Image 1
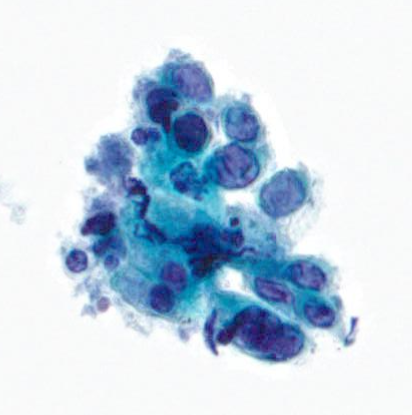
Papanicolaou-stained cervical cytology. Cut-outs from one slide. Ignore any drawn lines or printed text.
{"finding": "HSV-infected cell(s)", "category": "organism"}
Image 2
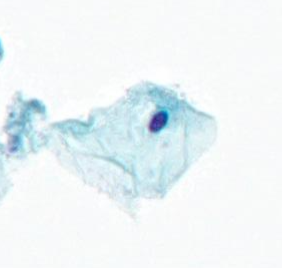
{"finding": "superficial squamous cell(s)", "category": "normal cellular component"}
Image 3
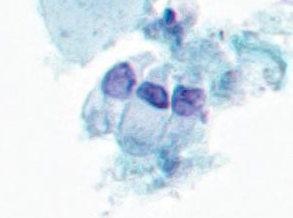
{"finding": "endocervical cell(s)", "category": "normal cellular component"}
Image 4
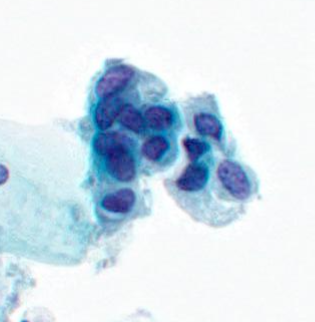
{"finding": "endocervical cells with repair", "category": "non-neoplastic finding"}
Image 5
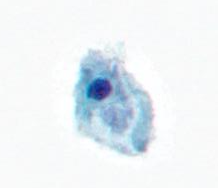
{"finding": "Gardnerella vaginalis", "category": "organism"}
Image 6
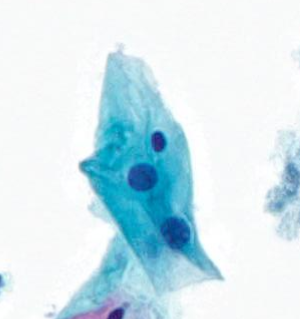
{"finding": "intermediate squamous cell(s)", "category": "normal cellular component"}